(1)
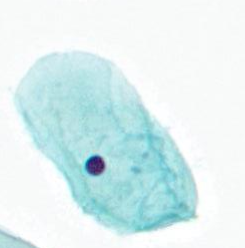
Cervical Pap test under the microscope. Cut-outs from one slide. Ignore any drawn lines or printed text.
{"finding": "superficial squamous cell(s)", "category": "normal cellular component"}
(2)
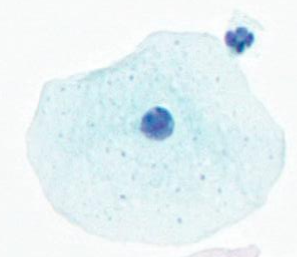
{"finding": "intermediate squamous cell(s)", "category": "normal cellular component"}
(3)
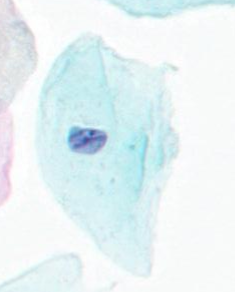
{"finding": "intermediate squamous cell(s)", "category": "normal cellular component"}
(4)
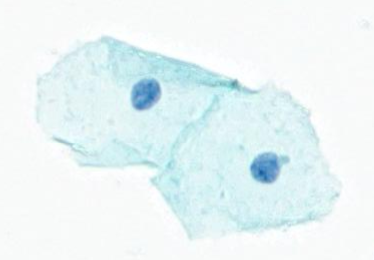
{"finding": "intermediate squamous cell(s)", "category": "normal cellular component"}
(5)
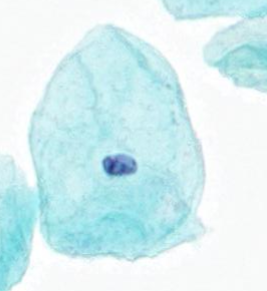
{"finding": "intermediate squamous cell(s)", "category": "normal cellular component"}